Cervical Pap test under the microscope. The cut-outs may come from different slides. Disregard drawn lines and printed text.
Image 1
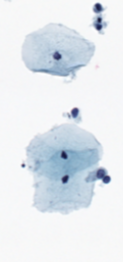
Read as superficial squamous cell(s).
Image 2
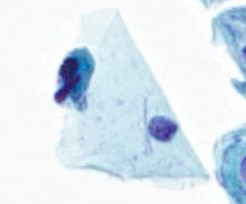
Read as LSIL.
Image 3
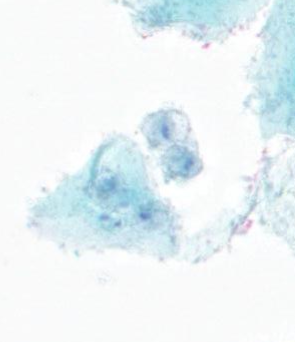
Interpretation: Trichomonas vaginalis.
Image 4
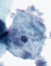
Shift in flora suggestive of bacterial vaginosis.